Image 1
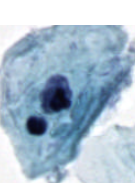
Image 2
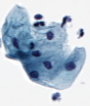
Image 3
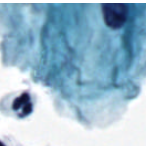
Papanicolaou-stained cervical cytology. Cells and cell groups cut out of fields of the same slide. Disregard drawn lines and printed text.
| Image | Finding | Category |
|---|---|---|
| 1 | superficial squamous cell(s) | normal cellular component |
| 2 | intermediate squamous cell(s) | normal cellular component |
| 3 | intermediate squamous cell(s) | normal cellular component |